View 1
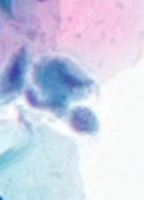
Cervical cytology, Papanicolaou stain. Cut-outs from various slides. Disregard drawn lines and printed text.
Trichomonas vaginalis.
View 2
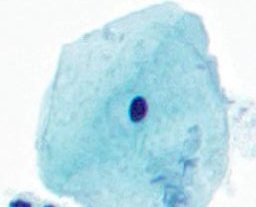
Seen here: superficial squamous cell(s) (category: normal cellular component).
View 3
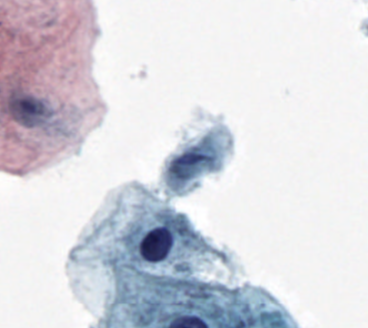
Interpretation: Trichomonas vaginalis.
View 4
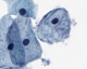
Read as shift in flora suggestive of bacterial vaginosis.
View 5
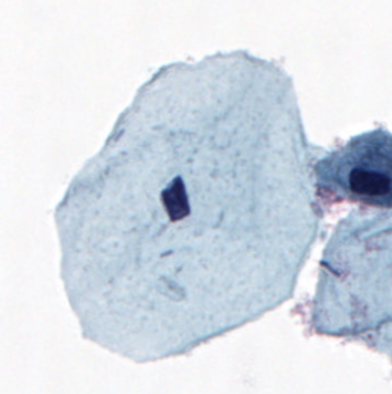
The finding here is intermediate squamous cell(s).